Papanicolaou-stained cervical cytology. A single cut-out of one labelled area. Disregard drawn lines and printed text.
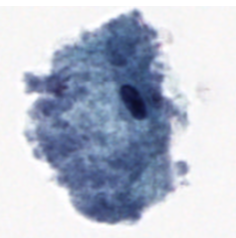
Shift in flora suggestive of bacterial vaginosis. Category: organism.